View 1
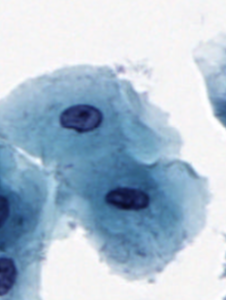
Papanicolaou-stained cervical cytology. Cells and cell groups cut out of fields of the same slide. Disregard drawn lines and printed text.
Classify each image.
Interpretation: intermediate squamous cell(s).
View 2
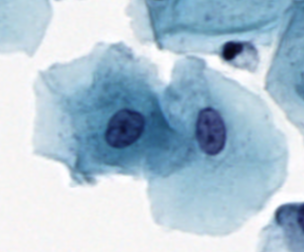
This shows intermediate squamous cell(s).
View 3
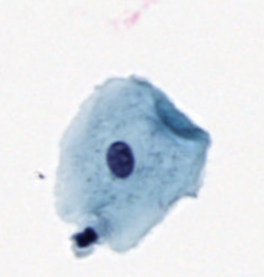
Superficial squamous cell(s). Category: normal cellular component.
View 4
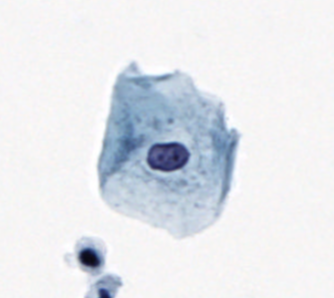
This shows intermediate squamous cell(s).
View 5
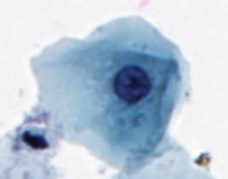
Interpretation: intermediate squamous cell(s).
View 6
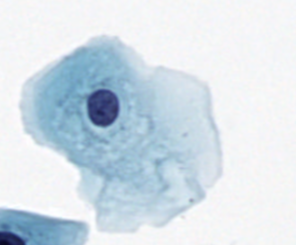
Intermediate squamous cell(s). Category: normal cellular component.
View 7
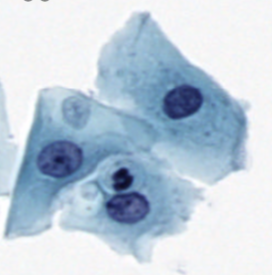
Intermediate squamous cell(s).
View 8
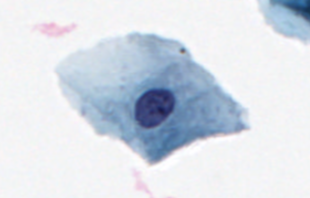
Intermediate squamous cell(s).